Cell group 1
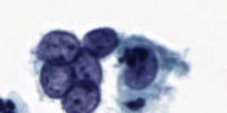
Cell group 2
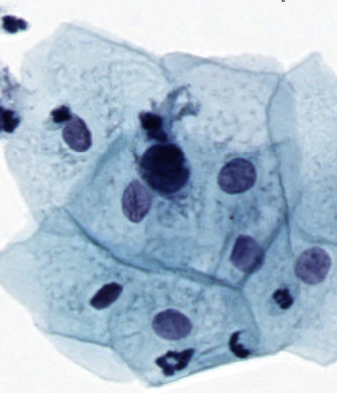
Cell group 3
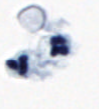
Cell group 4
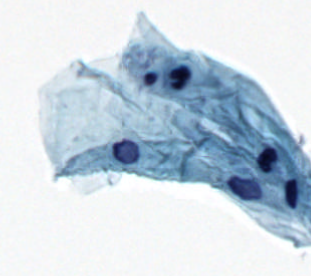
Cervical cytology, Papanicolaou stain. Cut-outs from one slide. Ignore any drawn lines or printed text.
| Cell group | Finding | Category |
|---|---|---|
| 1 | HSIL | epithelial cell abnormality, squamous |
| 2 | intermediate squamous cell(s) | normal cellular component |
| 3 | neutrophil(s) | - |
| 4 | intermediate squamous cell(s) | normal cellular component |